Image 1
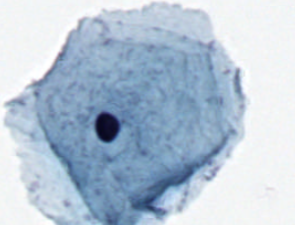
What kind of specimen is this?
Cervical Pap test under the microscope.
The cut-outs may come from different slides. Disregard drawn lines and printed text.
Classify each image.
Interpretation: superficial squamous cell(s).
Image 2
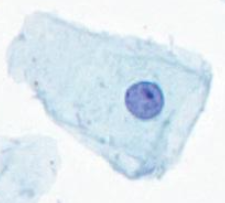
Seen here: intermediate squamous cell(s) (category: normal cellular component).
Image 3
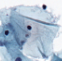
This shows intermediate squamous cell(s).
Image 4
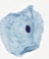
Superficial squamous cell(s).
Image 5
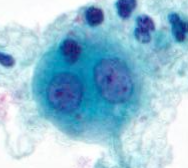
Seen here: squamous metaplasia (category: non-neoplastic finding).
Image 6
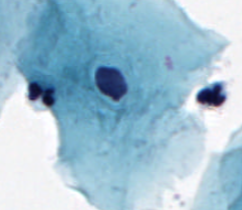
The finding here is intermediate squamous cell(s).
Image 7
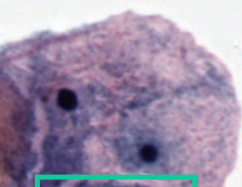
Interpretation: superficial squamous cell(s).
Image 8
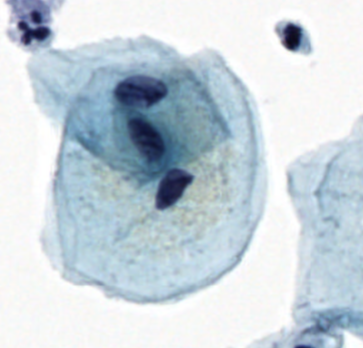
Intermediate squamous cell(s).